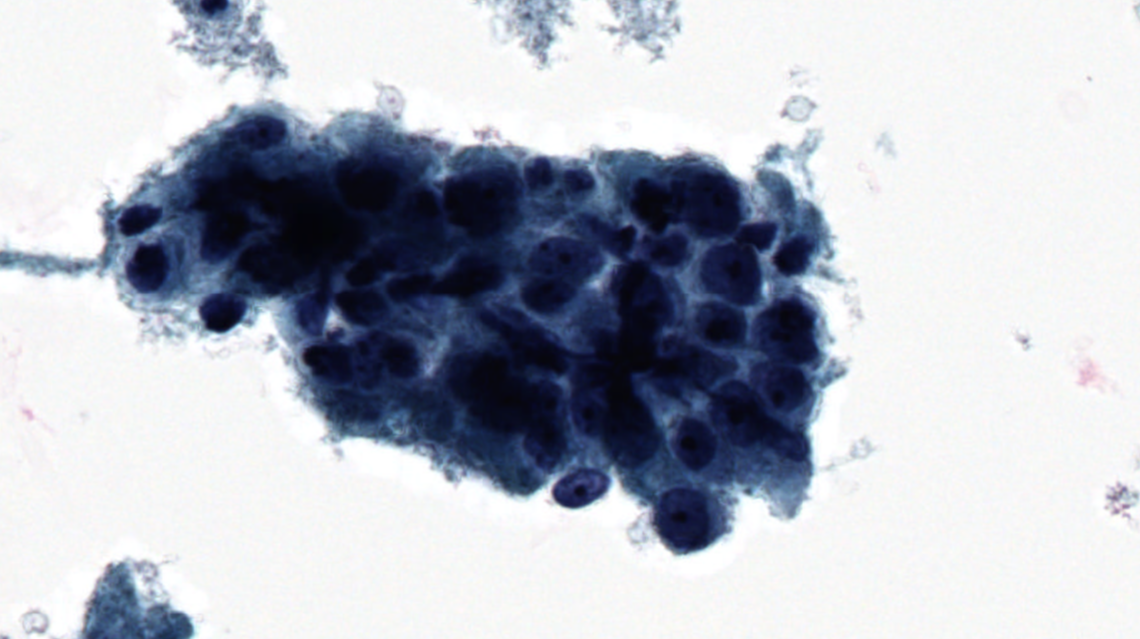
Gynecologic cytology (Pap test).
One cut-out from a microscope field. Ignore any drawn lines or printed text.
Interpretation: endocervical glandular cell(s).